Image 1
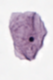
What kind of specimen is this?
Gynecologic cytology (Pap test).
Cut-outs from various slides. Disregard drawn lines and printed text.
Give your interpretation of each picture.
The finding here is superficial squamous cell(s).
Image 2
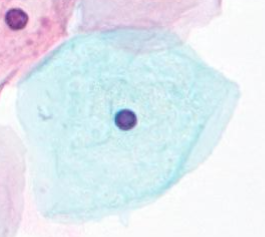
Read as superficial squamous cell(s).